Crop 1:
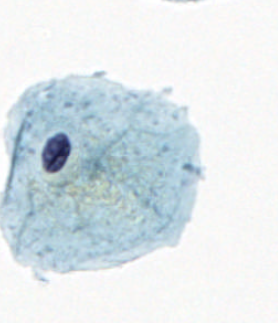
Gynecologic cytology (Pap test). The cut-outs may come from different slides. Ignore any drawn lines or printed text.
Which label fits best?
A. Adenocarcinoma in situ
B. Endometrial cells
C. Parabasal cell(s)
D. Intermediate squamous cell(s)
D. Intermediate squamous cell(s)
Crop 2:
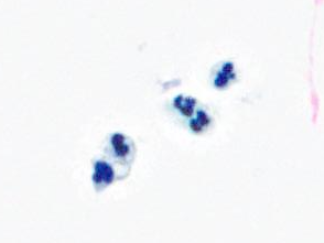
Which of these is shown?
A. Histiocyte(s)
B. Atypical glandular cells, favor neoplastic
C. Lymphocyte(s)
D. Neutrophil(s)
D. Neutrophil(s)